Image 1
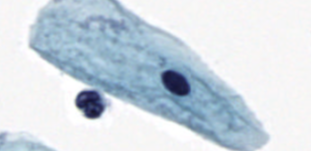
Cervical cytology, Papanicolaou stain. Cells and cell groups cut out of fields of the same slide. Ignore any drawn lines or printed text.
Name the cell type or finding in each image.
Superficial squamous cell(s).
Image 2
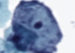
The finding here is shift in flora suggestive of bacterial vaginosis.
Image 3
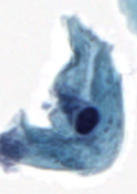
Interpretation: superficial squamous cell(s).
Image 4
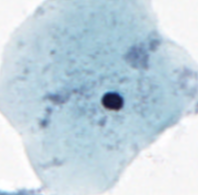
Superficial squamous cell(s). Category: normal cellular component.
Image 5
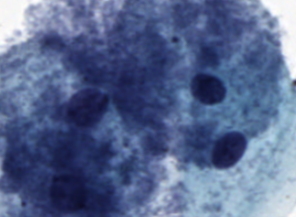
Interpretation: shift in flora suggestive of bacterial vaginosis.